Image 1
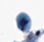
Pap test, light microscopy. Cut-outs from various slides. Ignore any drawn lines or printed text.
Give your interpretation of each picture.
Seen here: squamous metaplasia (category: non-neoplastic finding).
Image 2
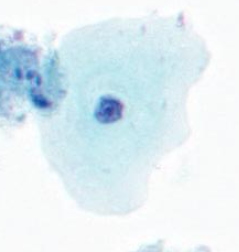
Superficial squamous cell(s).
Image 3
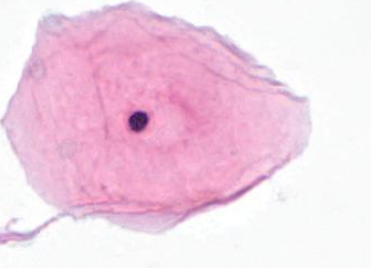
This shows superficial squamous cell(s).
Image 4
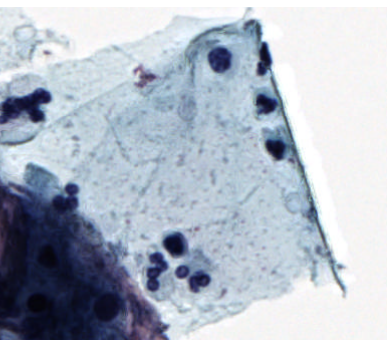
Read as intermediate squamous cell(s).
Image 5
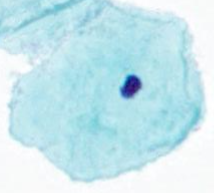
Superficial squamous cell(s).